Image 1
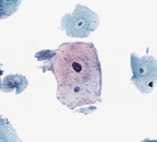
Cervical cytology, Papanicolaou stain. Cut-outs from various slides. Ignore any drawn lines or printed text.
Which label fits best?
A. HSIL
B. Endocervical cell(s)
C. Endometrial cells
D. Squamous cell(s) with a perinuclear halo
D. Squamous cell(s) with a perinuclear halo
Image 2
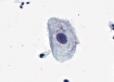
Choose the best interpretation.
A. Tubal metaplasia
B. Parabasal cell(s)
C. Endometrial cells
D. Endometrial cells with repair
B. Parabasal cell(s)